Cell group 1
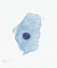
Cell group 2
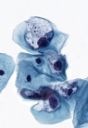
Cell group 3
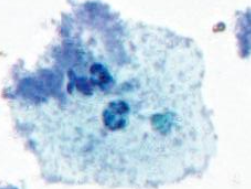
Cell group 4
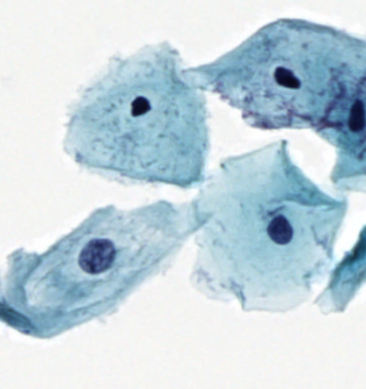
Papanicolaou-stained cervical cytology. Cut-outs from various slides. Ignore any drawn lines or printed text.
Cell group 1: intermediate squamous cell(s)
Cell group 2: low-grade squamous intraepithelial lesion (LSIL)
Cell group 3: shift in flora suggestive of bacterial vaginosis
Cell group 4: intermediate squamous cell(s)